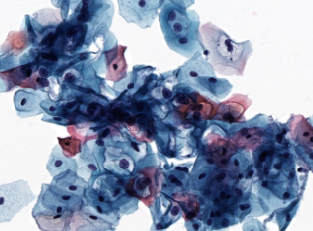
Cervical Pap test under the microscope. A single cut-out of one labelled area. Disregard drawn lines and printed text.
Interpretation: LSIL.